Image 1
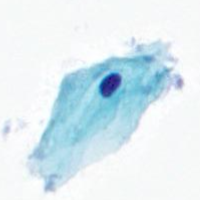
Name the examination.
Gynecologic cytology (Pap test).
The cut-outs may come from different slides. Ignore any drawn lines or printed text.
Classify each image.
Superficial squamous cell(s).
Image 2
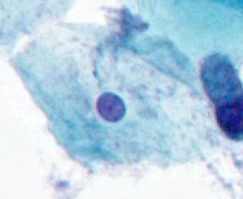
This shows intermediate squamous cell(s).
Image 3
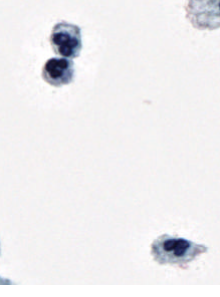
This shows polymorphonuclear neutrophil(s).
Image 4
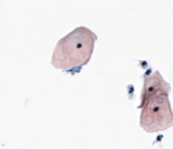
Interpretation: superficial squamous cell(s).
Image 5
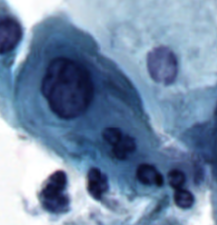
This shows atypical squamous cells, cannot exclude HSIL (ASC-H).
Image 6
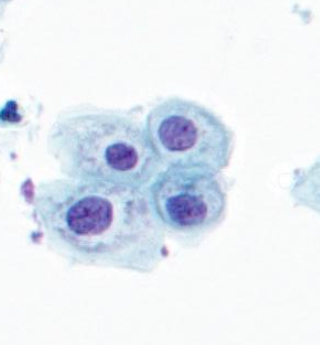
This shows atypical squamous cells, cannot exclude HSIL (ASC-H).